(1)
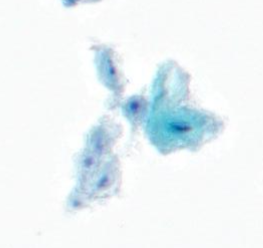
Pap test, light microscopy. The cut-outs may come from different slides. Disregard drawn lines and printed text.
Finding: Trichomonas vaginalis
Category: organism
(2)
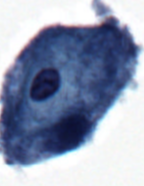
Finding: Gardnerella vaginalis
Category: organism
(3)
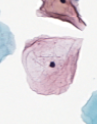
Finding: superficial squamous cell(s)
Category: normal cellular component